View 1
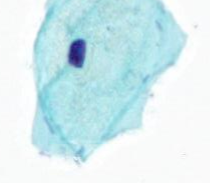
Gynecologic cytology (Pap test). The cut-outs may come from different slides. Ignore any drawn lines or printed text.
Read as superficial squamous cell(s).
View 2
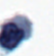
The finding here is polymorphonuclear neutrophil(s).
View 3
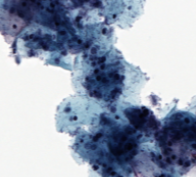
Seen here: Gardnerella vaginalis (shift in flora suggestive of bacterial vaginosis) (category: organism).
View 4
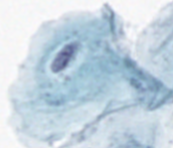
The finding here is squamous cell(s) with a perinuclear halo.
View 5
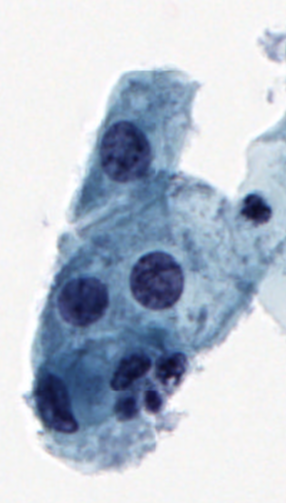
Squamous metaplasia.